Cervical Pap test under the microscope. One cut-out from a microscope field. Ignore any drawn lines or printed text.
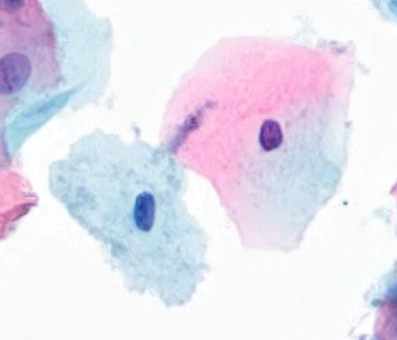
Finding: intermediate squamous cell(s)
Category: normal cellular component